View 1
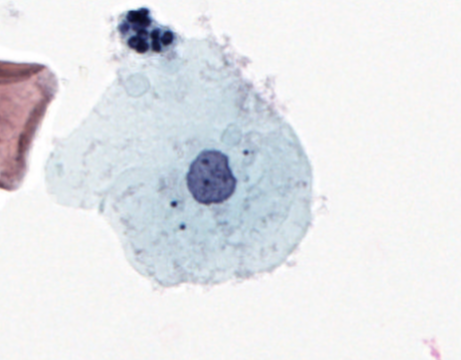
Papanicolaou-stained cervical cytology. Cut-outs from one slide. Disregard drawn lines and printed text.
Finding: squamous cell(s) with repair
Category: non-neoplastic finding
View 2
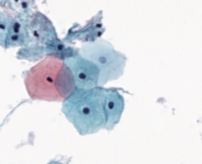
Finding: intermediate squamous cell(s)
Category: normal cellular component
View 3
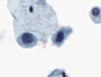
Finding: HSIL
Category: epithelial cell abnormality, squamous
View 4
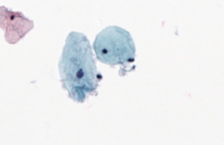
Finding: intermediate squamous cell(s)
Category: normal cellular component
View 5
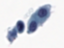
Finding: ASC-H
Category: epithelial cell abnormality, squamous